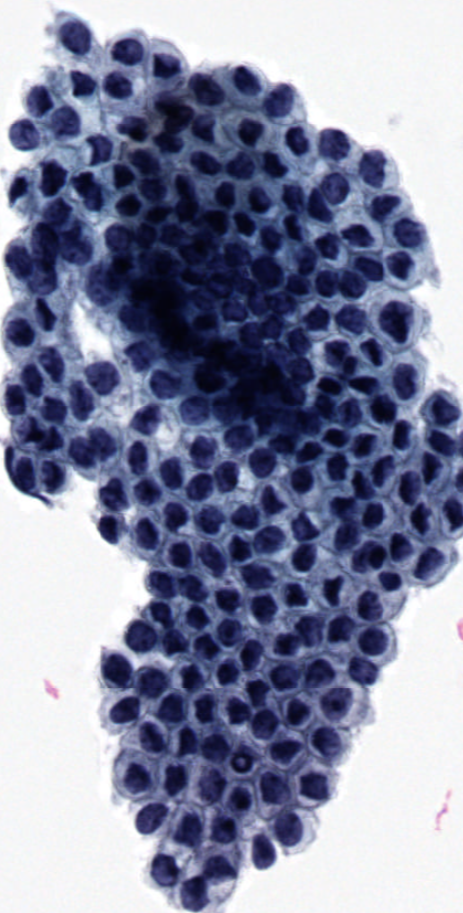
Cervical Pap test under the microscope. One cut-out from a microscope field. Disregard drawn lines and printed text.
Endocervical glandular cell(s).